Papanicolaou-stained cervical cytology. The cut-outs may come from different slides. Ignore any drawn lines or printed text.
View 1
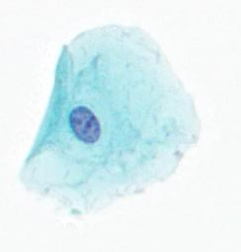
Read as intermediate squamous cell(s).
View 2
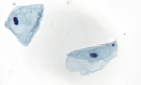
Read as intermediate squamous cell(s).
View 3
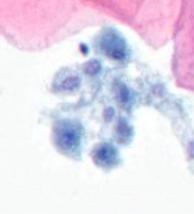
Trichomonas vaginalis.
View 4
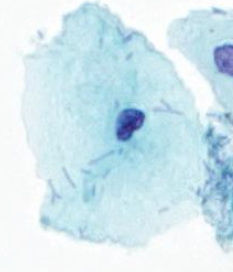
Interpretation: superficial squamous cell(s).
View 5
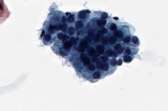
Endocervical glandular cell(s). Category: normal cellular component.
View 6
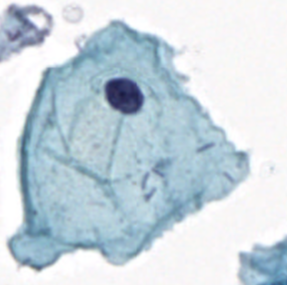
Superficial squamous cell(s). Category: normal cellular component.